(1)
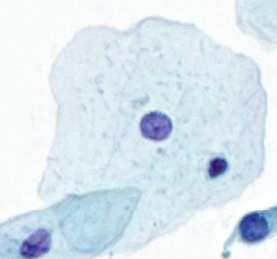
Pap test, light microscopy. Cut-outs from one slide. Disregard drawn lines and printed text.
Intermediate squamous cell(s). Category: normal cellular component.
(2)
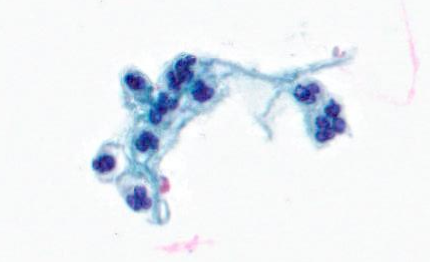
Read as polymorphonuclear neutrophil(s).
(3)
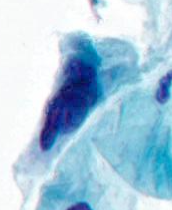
Interpretation: cellular changes consistent with herpes simplex virus.
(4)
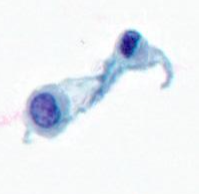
This shows histiocyte(s).
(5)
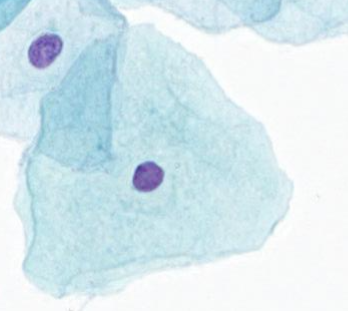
Intermediate squamous cell(s). Category: normal cellular component.
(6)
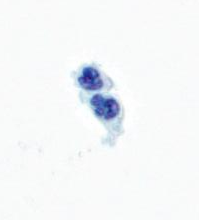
Polymorphonuclear neutrophil(s).